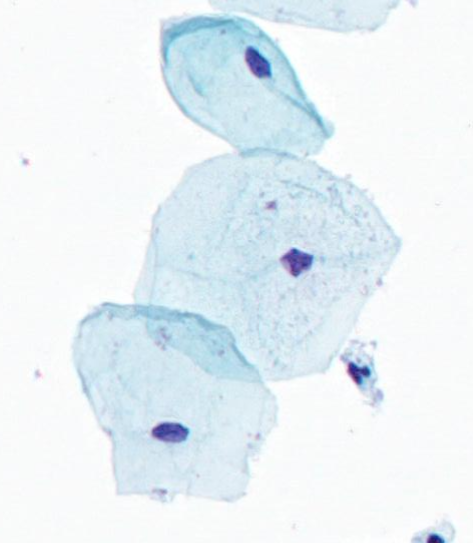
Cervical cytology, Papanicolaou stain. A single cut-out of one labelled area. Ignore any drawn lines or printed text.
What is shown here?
The finding here is intermediate squamous cell(s).